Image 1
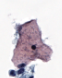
Cervical cytology, Papanicolaou stain.
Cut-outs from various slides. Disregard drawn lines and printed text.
Superficial squamous cell(s). Category: normal cellular component.
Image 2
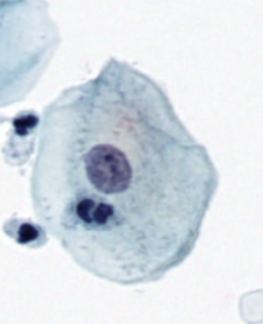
This shows intermediate squamous cell(s).
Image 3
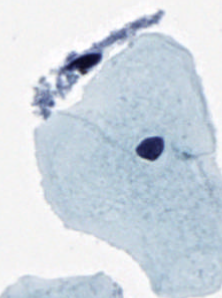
Intermediate squamous cell(s). Category: normal cellular component.
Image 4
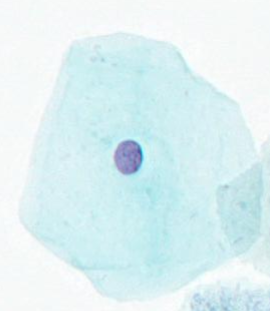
The finding here is intermediate squamous cell(s).
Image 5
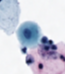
Seen here: parabasal cell(s) (category: normal cellular component).
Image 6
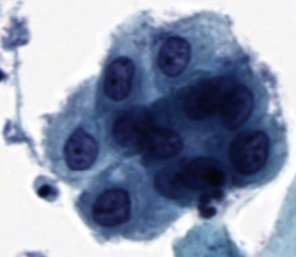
Interpretation: endocervical glandular cell(s).
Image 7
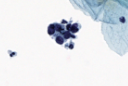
Interpretation: HSIL.
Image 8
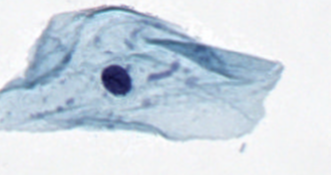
Intermediate squamous cell(s). Category: normal cellular component.